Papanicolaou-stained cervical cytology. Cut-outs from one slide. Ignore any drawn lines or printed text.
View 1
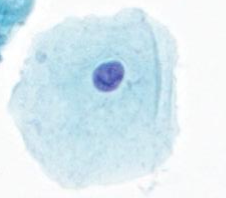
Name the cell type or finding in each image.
Seen here: intermediate squamous cell(s) (category: normal cellular component).
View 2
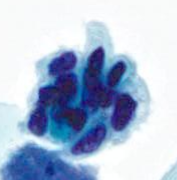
Read as high-grade squamous intraepithelial lesion (HSIL).